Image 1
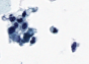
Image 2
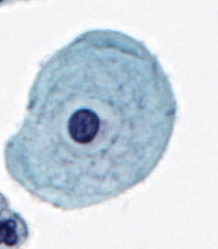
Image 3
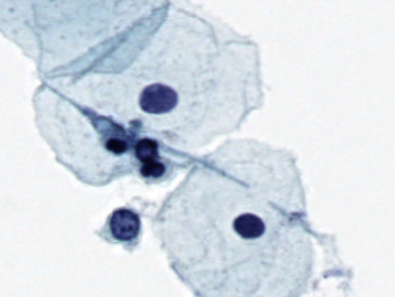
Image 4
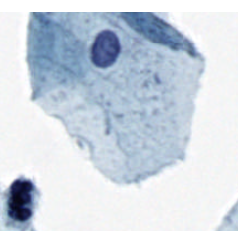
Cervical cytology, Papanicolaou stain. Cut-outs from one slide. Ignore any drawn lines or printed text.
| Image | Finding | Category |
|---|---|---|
| 1 | neutrophil(s) | - |
| 2 | intermediate squamous cell(s) | normal cellular component |
| 3 | intermediate squamous cell(s) | normal cellular component |
| 4 | intermediate squamous cell(s) | normal cellular component |